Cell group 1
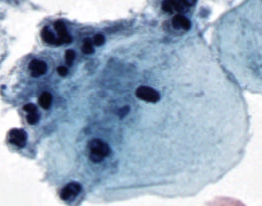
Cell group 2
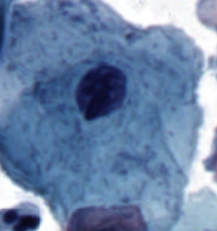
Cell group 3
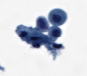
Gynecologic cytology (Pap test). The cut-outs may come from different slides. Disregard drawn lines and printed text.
Cell group 1: superficial squamous cell(s)
Cell group 2: intermediate squamous cell(s)
Cell group 3: parabasal cell(s)